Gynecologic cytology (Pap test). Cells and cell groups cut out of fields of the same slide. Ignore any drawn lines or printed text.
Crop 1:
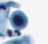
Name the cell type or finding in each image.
The finding here is squamous metaplasia.
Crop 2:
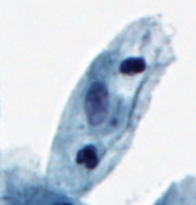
Intermediate squamous cell(s). Category: normal cellular component.
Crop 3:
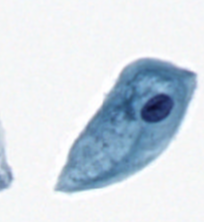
Intermediate squamous cell(s). Category: normal cellular component.
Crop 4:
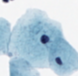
Interpretation: intermediate squamous cell(s).
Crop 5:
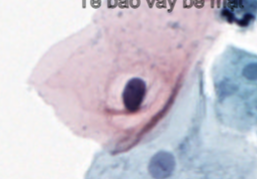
Intermediate squamous cell(s). Category: normal cellular component.